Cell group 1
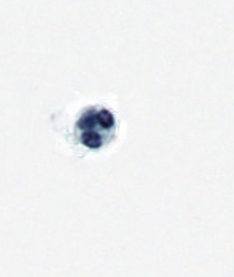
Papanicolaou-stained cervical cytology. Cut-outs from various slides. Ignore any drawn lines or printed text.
Neutrophil(s).
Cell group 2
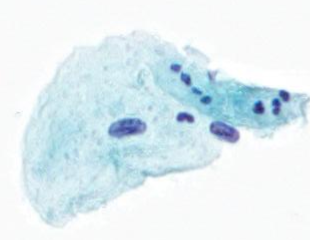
Intermediate squamous cell(s).
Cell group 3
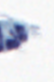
Read as neutrophil(s).
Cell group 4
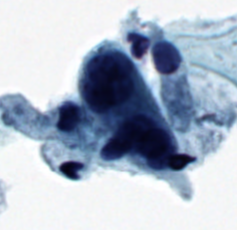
Squamous metaplasia.
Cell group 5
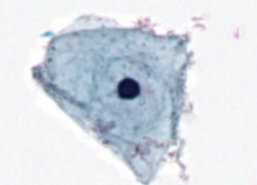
Seen here: intermediate squamous cell(s) (category: normal cellular component).